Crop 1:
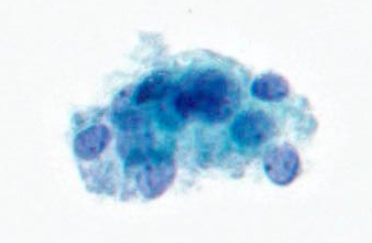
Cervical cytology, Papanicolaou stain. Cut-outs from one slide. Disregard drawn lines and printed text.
This shows endocervical glandular cell(s).
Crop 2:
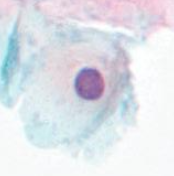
The finding here is intermediate squamous cell(s).
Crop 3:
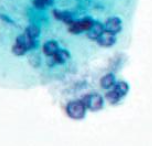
The finding here is neutrophil(s).